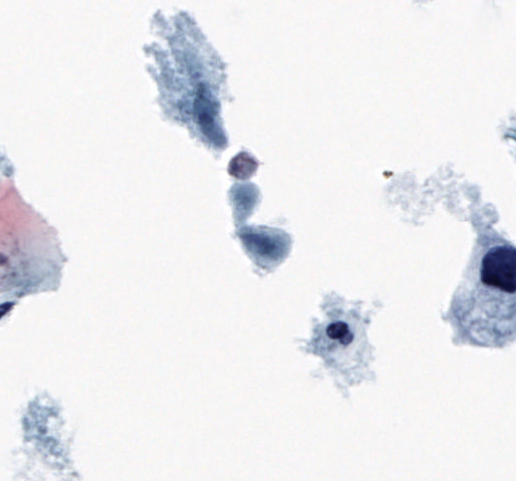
Cervical Pap test under the microscope.
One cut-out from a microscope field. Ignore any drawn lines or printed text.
The finding here is Trichomonas vaginalis.